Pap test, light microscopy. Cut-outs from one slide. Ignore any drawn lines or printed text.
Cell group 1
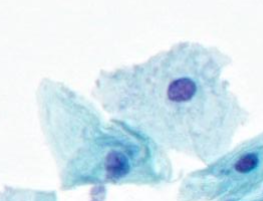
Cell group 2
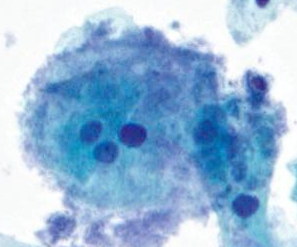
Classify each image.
Cell group 1: intermediate squamous cell(s)
Cell group 2: Gardnerella vaginalis (shift in flora suggestive of bacterial vaginosis)